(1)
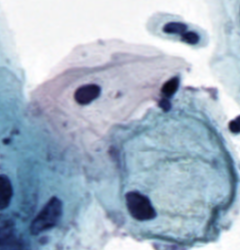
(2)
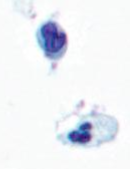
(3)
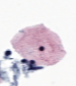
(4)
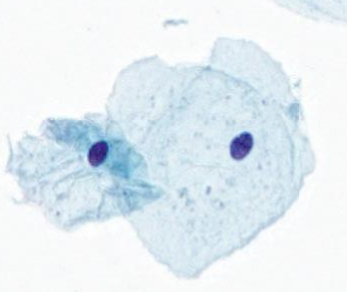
Pap test, light microscopy.
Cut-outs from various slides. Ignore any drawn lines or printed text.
Image 1: superficial squamous cell(s)
Image 2: polymorphonuclear neutrophil(s)
Image 3: superficial squamous cell(s)
Image 4: superficial squamous cell(s)